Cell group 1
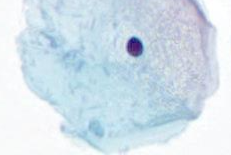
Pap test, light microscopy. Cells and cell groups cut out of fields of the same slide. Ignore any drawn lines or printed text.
Superficial squamous cell(s). Category: normal cellular component.
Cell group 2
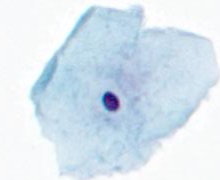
Interpretation: superficial squamous cell(s).
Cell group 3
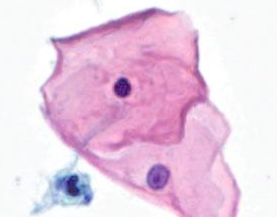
This shows superficial squamous cell(s).
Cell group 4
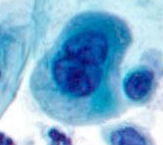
Interpretation: ASC-H.